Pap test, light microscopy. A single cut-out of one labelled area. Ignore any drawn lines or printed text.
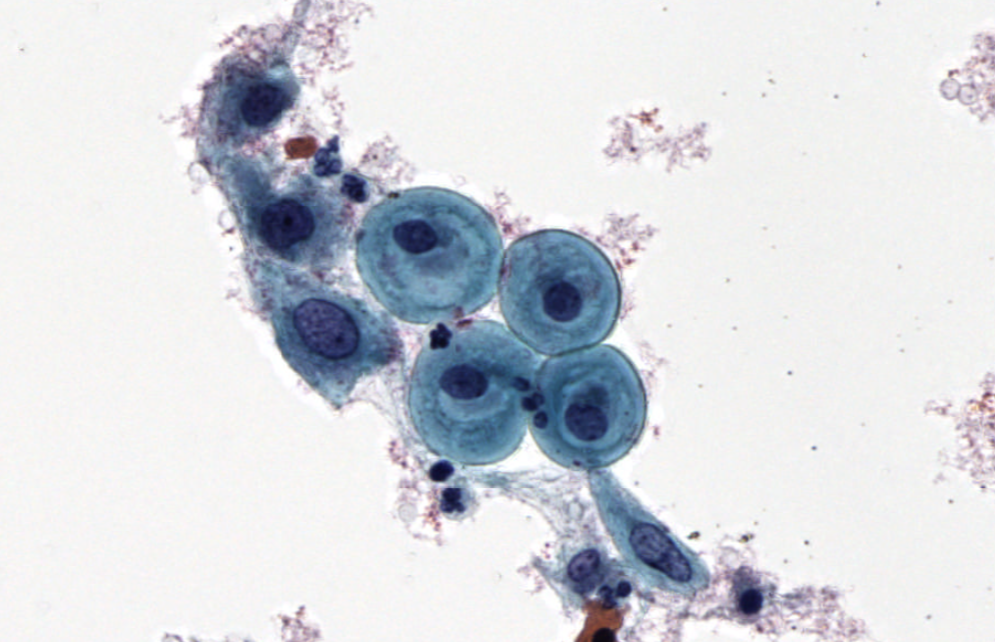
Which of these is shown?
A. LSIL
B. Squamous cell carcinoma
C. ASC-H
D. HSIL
D. HSIL